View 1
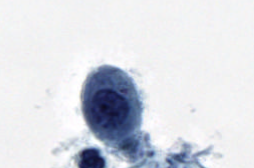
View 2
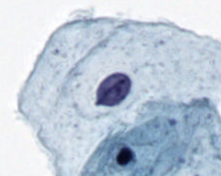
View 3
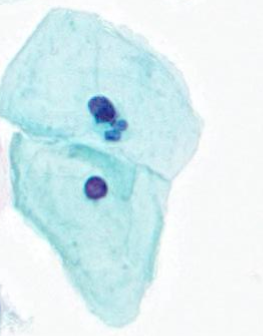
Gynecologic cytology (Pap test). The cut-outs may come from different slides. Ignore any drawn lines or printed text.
View 1: parabasal cell(s)
View 2: intermediate squamous cell(s)
View 3: intermediate squamous cell(s)